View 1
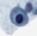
Papanicolaou-stained cervical cytology.
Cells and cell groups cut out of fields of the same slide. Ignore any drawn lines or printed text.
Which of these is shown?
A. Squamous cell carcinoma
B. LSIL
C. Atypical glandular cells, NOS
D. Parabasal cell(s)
D. Parabasal cell(s)
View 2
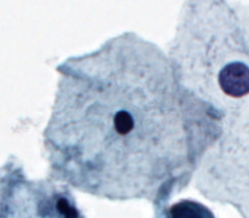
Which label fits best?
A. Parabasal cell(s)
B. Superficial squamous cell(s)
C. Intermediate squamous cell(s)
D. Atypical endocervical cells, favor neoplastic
B. Superficial squamous cell(s)